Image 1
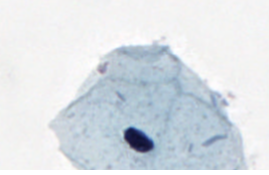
Papanicolaou-stained cervical cytology.
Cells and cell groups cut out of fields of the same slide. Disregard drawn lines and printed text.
Finding: intermediate squamous cell(s)
Category: normal cellular component
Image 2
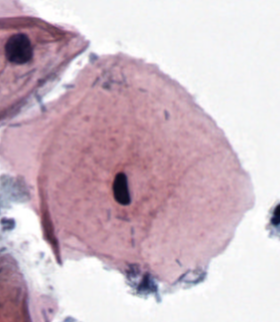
Finding: superficial squamous cell(s)
Category: normal cellular component
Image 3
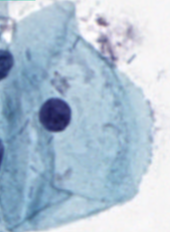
Finding: intermediate squamous cell(s)
Category: normal cellular component
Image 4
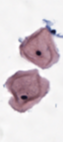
Finding: superficial squamous cell(s)
Category: normal cellular component
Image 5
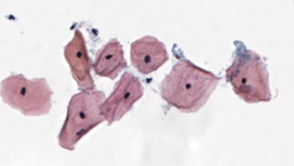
Finding: superficial squamous cell(s)
Category: normal cellular component
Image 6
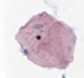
Finding: superficial squamous cell(s)
Category: normal cellular component